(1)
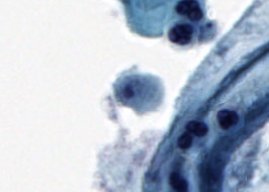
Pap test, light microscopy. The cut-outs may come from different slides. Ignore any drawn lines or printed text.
This shows Trichomonas vaginalis.
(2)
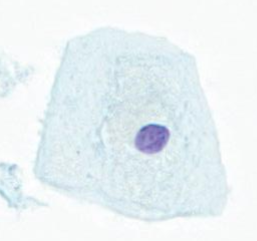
The finding here is intermediate squamous cell(s).
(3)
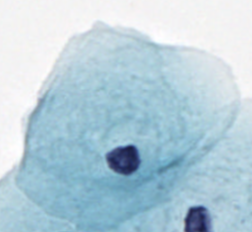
Read as superficial squamous cell(s).
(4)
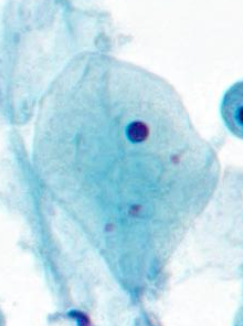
Seen here: superficial squamous cell(s) (category: normal cellular component).
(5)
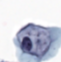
This shows atypical squamous cells of undetermined significance (ASC-US).
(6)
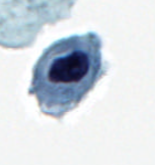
Read as ASC-H.